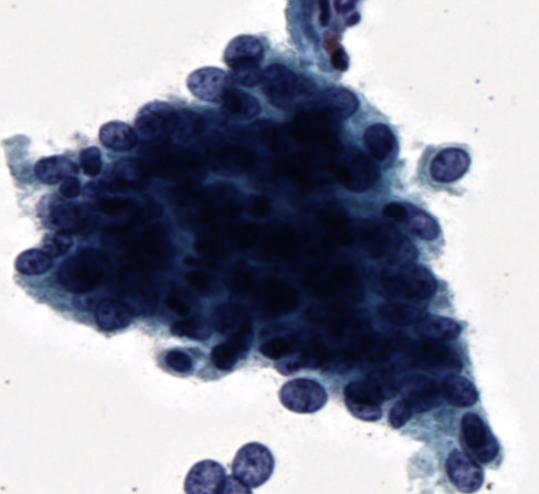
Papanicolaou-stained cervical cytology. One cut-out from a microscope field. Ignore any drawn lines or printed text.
Finding: high-grade squamous intraepithelial lesion (HSIL)
Category: epithelial cell abnormality, squamous